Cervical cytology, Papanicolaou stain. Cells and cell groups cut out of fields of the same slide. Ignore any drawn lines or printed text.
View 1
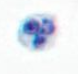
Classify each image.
Read as polymorphonuclear neutrophil(s).
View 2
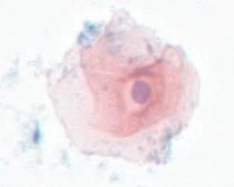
Read as superficial squamous cell(s).
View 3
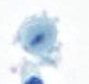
Trichomonas vaginalis.
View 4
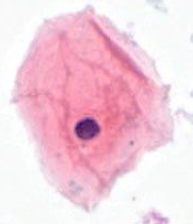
Superficial squamous cell(s).
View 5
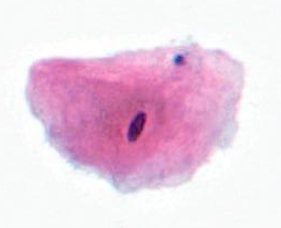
This shows superficial squamous cell(s).
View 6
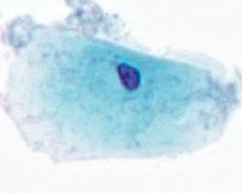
This shows superficial squamous cell(s).
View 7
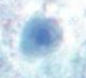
Trichomonas vaginalis.
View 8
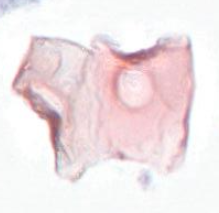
Superficial squamous cell(s). Category: normal cellular component.